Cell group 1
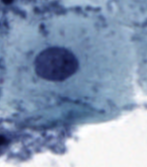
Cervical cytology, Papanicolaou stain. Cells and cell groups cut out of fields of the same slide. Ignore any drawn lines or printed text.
Finding: intermediate squamous cell(s)
Category: normal cellular component
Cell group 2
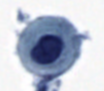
Finding: parabasal cell(s)
Category: normal cellular component
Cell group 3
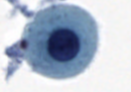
Finding: parabasal cell(s)
Category: normal cellular component
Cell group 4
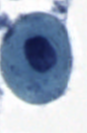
Finding: parabasal cell(s)
Category: normal cellular component
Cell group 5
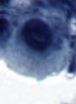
Finding: parabasal cell(s)
Category: normal cellular component
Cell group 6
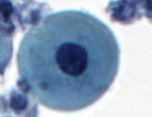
Finding: parabasal cell(s)
Category: normal cellular component